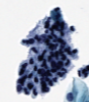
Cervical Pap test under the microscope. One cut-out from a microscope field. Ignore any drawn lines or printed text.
The finding here is polymorphonuclear neutrophil(s).